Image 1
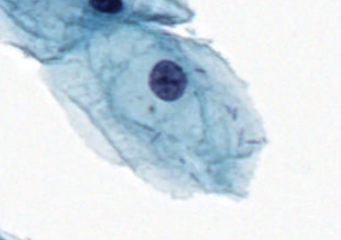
Pap test, light microscopy.
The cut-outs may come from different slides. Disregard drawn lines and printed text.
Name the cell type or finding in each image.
Intermediate squamous cell(s).
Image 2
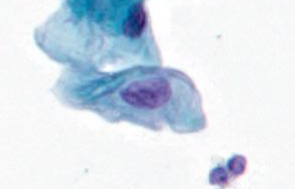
Atypical squamous cells of undetermined significance (ASC-US). Category: epithelial cell abnormality, squamous.
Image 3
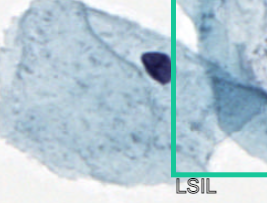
Intermediate squamous cell(s).